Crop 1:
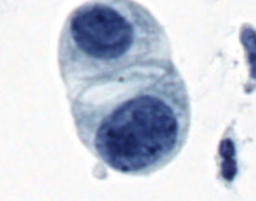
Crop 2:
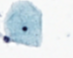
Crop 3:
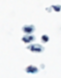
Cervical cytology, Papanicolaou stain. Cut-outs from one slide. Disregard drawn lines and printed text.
{"crop_1": "ASC-H", "crop_2": "superficial squamous cell(s)", "crop_3": "neutrophil(s)"}